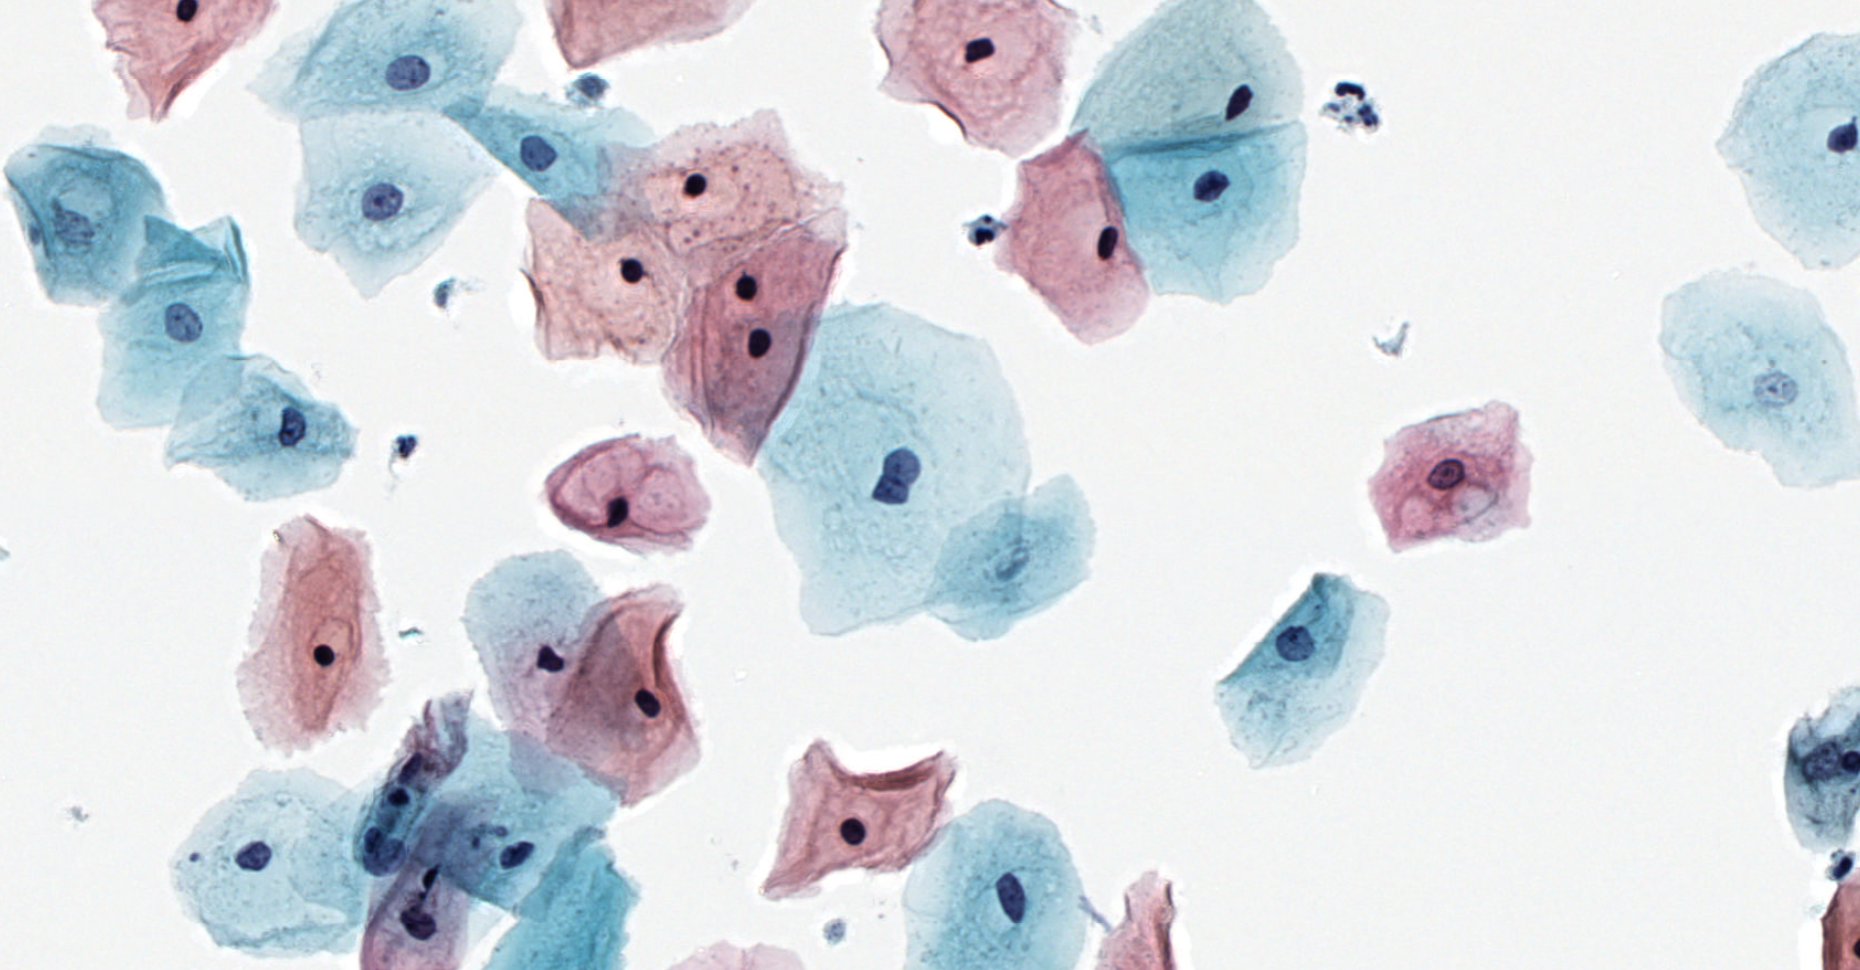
Cervical cytology, Papanicolaou stain.
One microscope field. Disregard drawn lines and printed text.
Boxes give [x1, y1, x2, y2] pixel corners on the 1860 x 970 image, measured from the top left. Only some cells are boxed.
1. Intermediate squamous cell(s): [681, 312, 1129, 660]